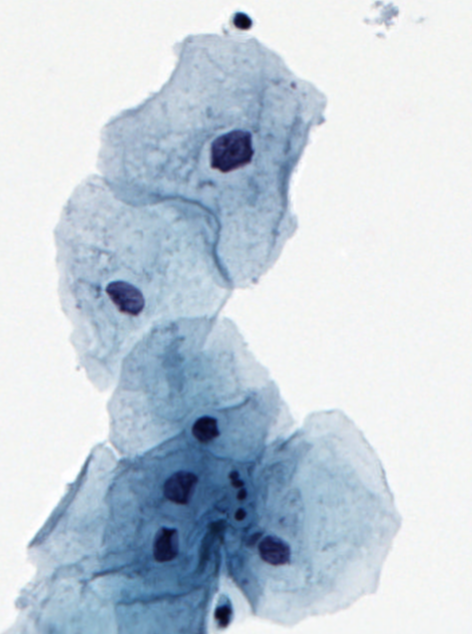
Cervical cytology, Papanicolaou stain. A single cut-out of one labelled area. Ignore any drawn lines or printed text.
Intermediate squamous cell(s). Category: normal cellular component.